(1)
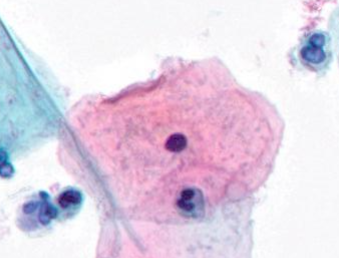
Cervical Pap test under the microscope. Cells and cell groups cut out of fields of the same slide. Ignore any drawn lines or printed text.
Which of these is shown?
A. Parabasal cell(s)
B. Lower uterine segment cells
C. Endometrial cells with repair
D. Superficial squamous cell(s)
D. Superficial squamous cell(s)
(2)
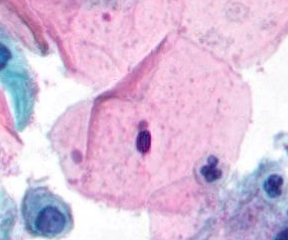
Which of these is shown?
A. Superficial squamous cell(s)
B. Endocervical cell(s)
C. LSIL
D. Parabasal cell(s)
A. Superficial squamous cell(s)